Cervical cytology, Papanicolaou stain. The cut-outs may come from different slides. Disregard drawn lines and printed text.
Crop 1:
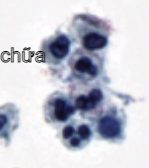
Finding: polymorphonuclear neutrophil(s)
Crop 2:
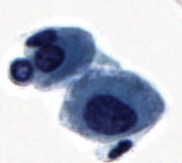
Finding: high-grade squamous intraepithelial lesion (HSIL)
Category: epithelial cell abnormality, squamous